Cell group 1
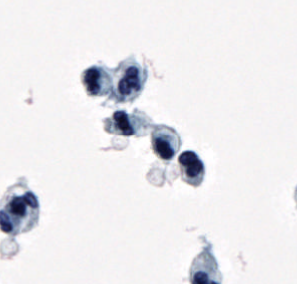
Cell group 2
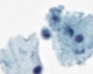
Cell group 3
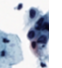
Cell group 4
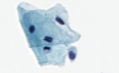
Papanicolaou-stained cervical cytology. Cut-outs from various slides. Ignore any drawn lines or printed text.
Cell group 1: polymorphonuclear neutrophil(s)
Cell group 2: Trichomonas vaginalis
Cell group 3: ASC-H
Cell group 4: intermediate squamous cell(s)